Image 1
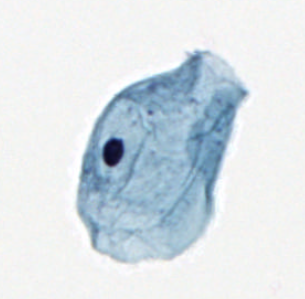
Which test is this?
Papanicolaou-stained cervical cytology.
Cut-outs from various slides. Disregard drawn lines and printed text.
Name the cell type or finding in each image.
Superficial squamous cell(s). Category: normal cellular component.
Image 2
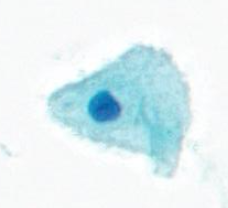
Seen here: squamous metaplasia (category: non-neoplastic finding).
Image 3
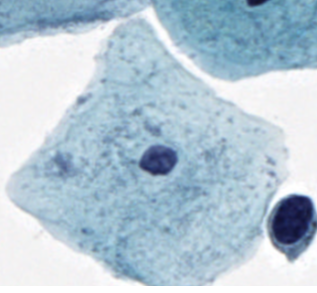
This shows intermediate squamous cell(s).